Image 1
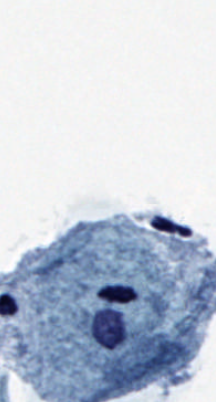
Cervical Pap test under the microscope.
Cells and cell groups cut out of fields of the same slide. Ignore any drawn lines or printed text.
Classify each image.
Interpretation: intermediate squamous cell(s).
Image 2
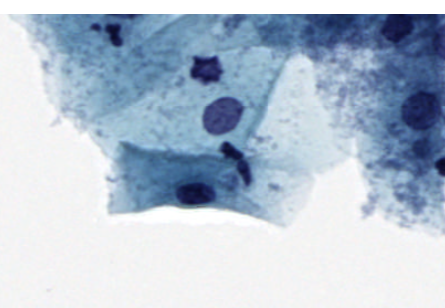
Intermediate squamous cell(s).
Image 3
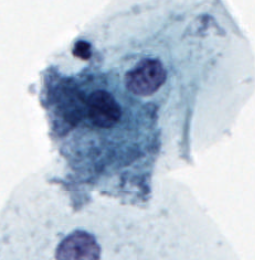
The finding here is shift in flora suggestive of bacterial vaginosis.
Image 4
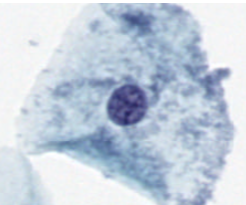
Seen here: intermediate squamous cell(s) (category: normal cellular component).
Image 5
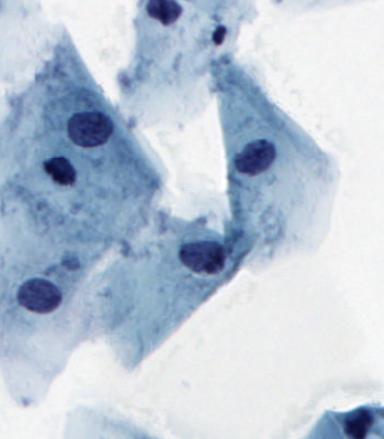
Intermediate squamous cell(s).
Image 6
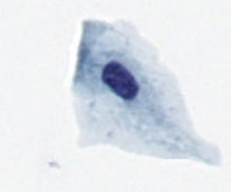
This shows superficial squamous cell(s).